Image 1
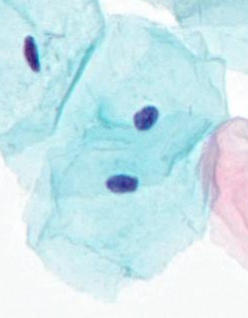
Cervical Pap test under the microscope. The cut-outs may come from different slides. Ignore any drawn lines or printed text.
Intermediate squamous cell(s).
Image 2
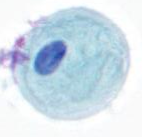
Intermediate squamous cell(s). Category: normal cellular component.